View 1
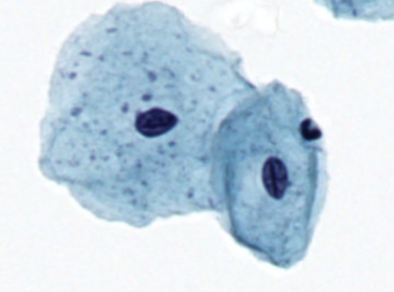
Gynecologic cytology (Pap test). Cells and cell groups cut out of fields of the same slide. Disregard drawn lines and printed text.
Finding: intermediate squamous cell(s)
Category: normal cellular component
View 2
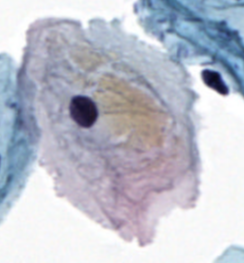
Finding: superficial squamous cell(s)
Category: normal cellular component
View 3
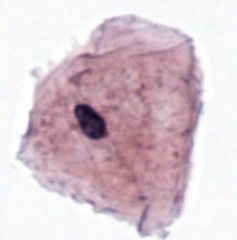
Finding: superficial squamous cell(s)
Category: normal cellular component
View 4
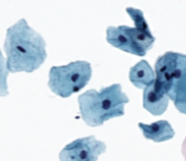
Finding: intermediate squamous cell(s)
Category: normal cellular component
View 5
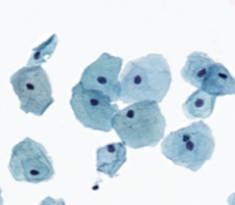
Finding: intermediate squamous cell(s)
Category: normal cellular component